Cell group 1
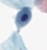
Gynecologic cytology (Pap test).
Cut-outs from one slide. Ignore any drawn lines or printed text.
Seen here: squamous metaplasia (category: non-neoplastic finding).
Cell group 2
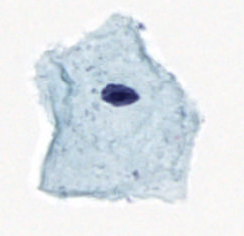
Interpretation: intermediate squamous cell(s).
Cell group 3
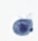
Interpretation: parabasal cell(s).
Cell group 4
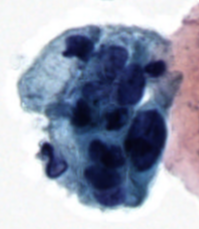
This shows endocervical glandular cell(s).
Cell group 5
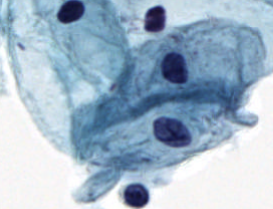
Seen here: intermediate squamous cell(s) (category: normal cellular component).